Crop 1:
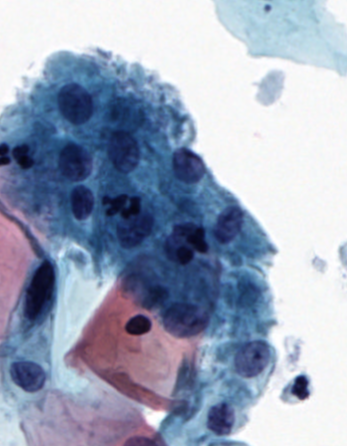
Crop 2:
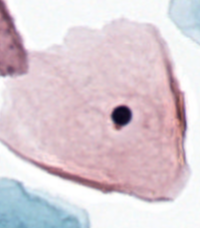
Cervical cytology, Papanicolaou stain.
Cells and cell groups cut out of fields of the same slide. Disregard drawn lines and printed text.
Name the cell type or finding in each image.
Crop 1: parabasal cell(s)
Crop 2: superficial squamous cell(s)